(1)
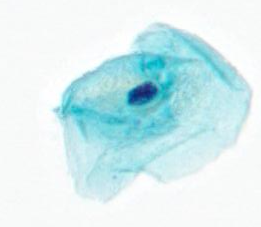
Pap test, light microscopy.
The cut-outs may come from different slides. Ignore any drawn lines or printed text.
Read as intermediate squamous cell(s).
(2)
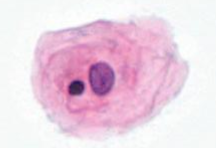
This shows keratotic change.
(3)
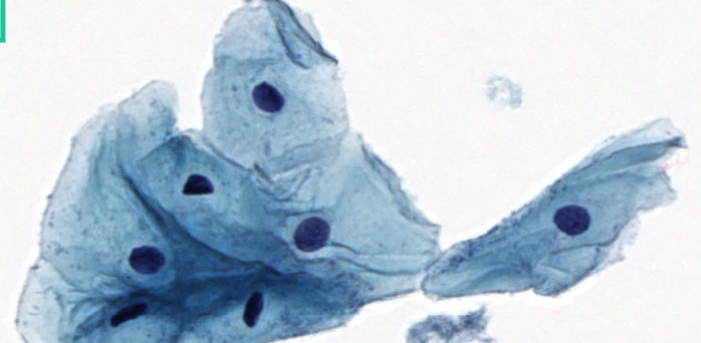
Read as intermediate squamous cell(s).
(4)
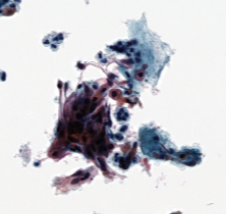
Read as squamous cell carcinoma (SCC).
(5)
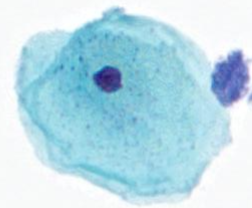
Seen here: superficial squamous cell(s) (category: normal cellular component).